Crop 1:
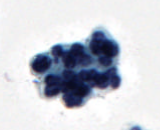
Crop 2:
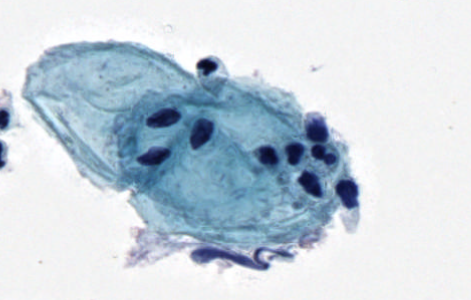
Cervical cytology, Papanicolaou stain.
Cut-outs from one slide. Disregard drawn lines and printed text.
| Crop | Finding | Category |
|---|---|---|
| 1 | neutrophil(s) | - |
| 2 | intermediate squamous cell(s) | normal cellular component |